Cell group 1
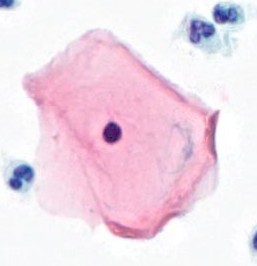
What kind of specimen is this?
Gynecologic cytology (Pap test).
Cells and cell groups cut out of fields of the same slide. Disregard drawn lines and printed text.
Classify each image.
Superficial squamous cell(s). Category: normal cellular component.
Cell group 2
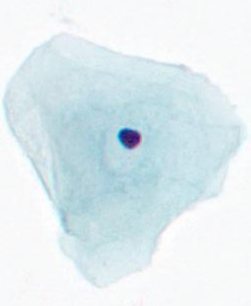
Seen here: superficial squamous cell(s) (category: normal cellular component).
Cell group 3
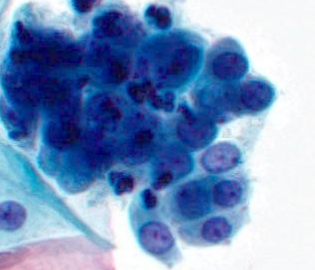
This shows endocervical glandular cell(s).
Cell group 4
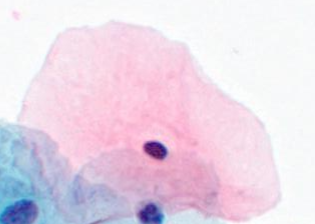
Superficial squamous cell(s).
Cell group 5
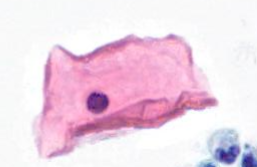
Seen here: superficial squamous cell(s) (category: normal cellular component).
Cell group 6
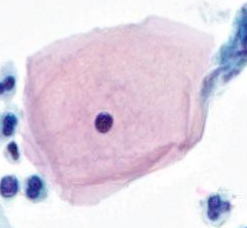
Superficial squamous cell(s). Category: normal cellular component.
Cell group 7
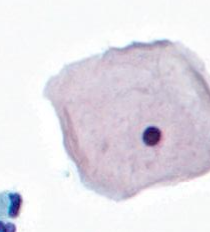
Superficial squamous cell(s). Category: normal cellular component.
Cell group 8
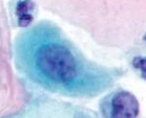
The finding here is squamous metaplasia.